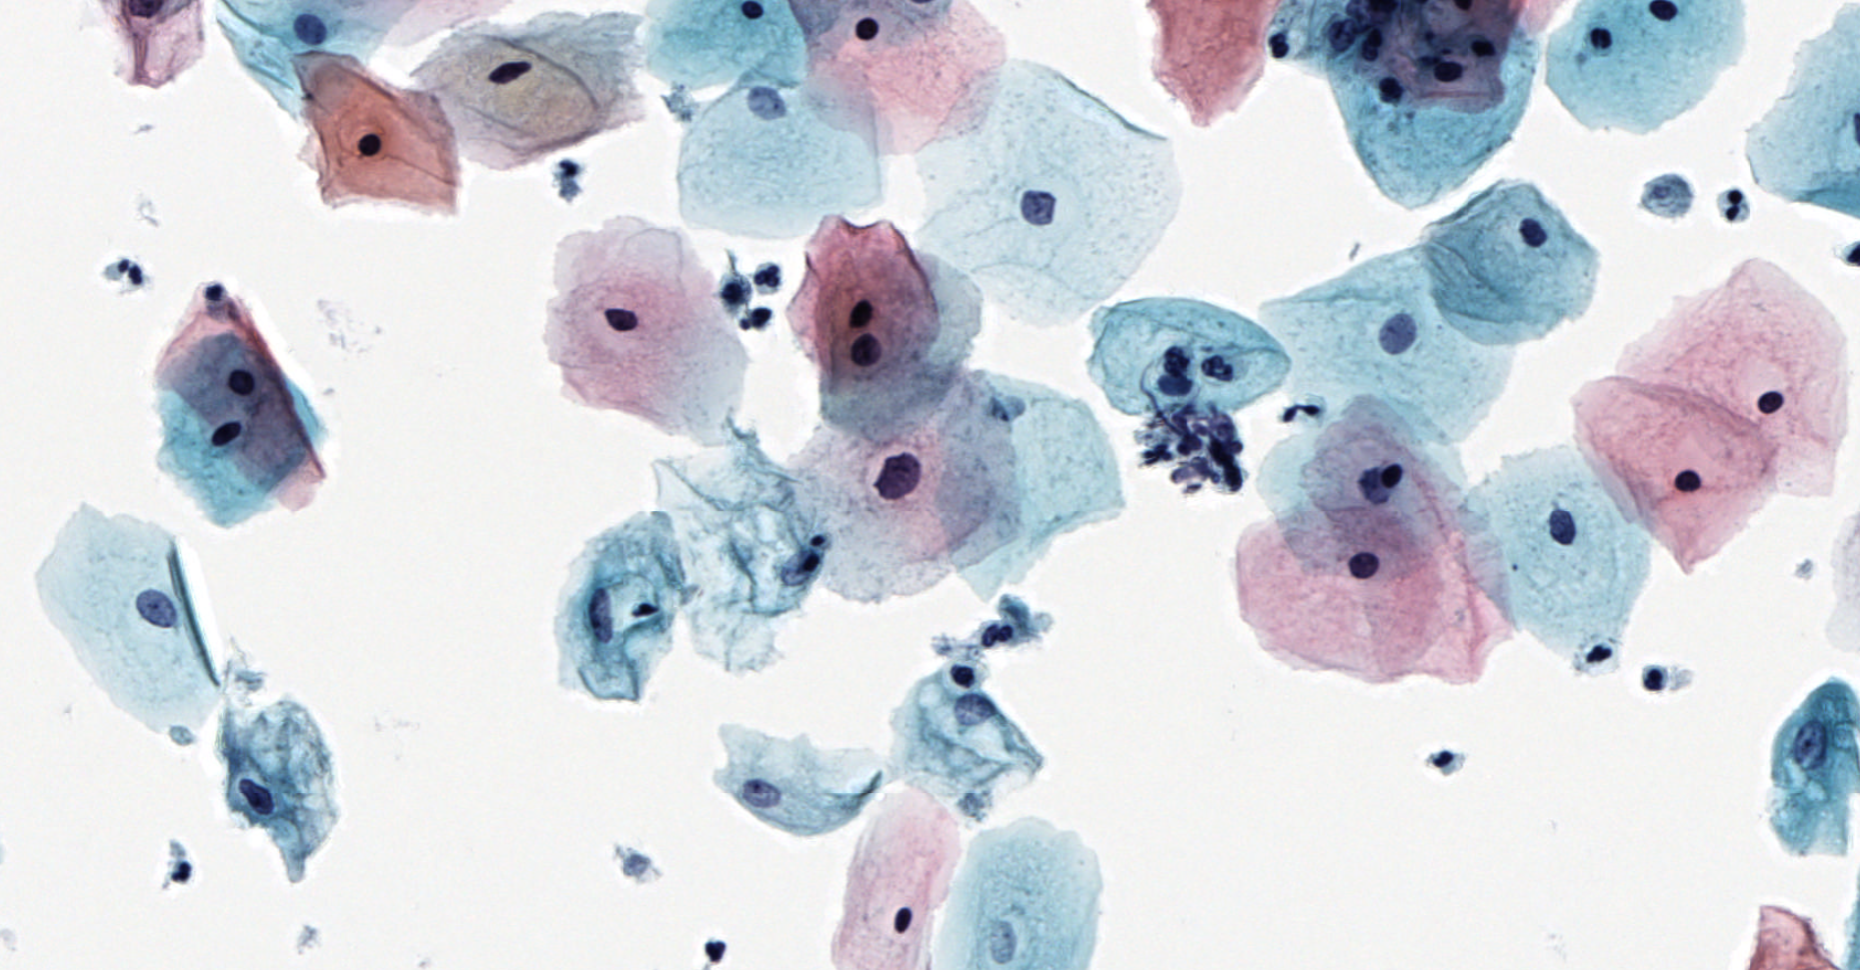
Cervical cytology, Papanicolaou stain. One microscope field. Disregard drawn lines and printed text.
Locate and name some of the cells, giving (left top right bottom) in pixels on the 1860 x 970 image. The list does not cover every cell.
Intermediate squamous cell(s) at (31 504 260 764)
Superficial squamous cell(s) at (99 253 357 502)
Superficial squamous cell(s) at (253 58 520 282)
Superficial squamous cell(s) at (536 228 767 434)
Intermediate squamous cell(s) at (667 20 857 201)
Superficial squamous cell(s) at (767 755 1032 970)
Squamous cell(s) with repair at (771 384 1054 629)
Intermediate squamous cell(s) at (898 77 1197 335)
Intermediate squamous cell(s) at (1278 253 1511 445)
Intermediate squamous cell(s) at (1459 450 1695 715)
Superficial squamous cell(s) at (1622 217 1833 441)